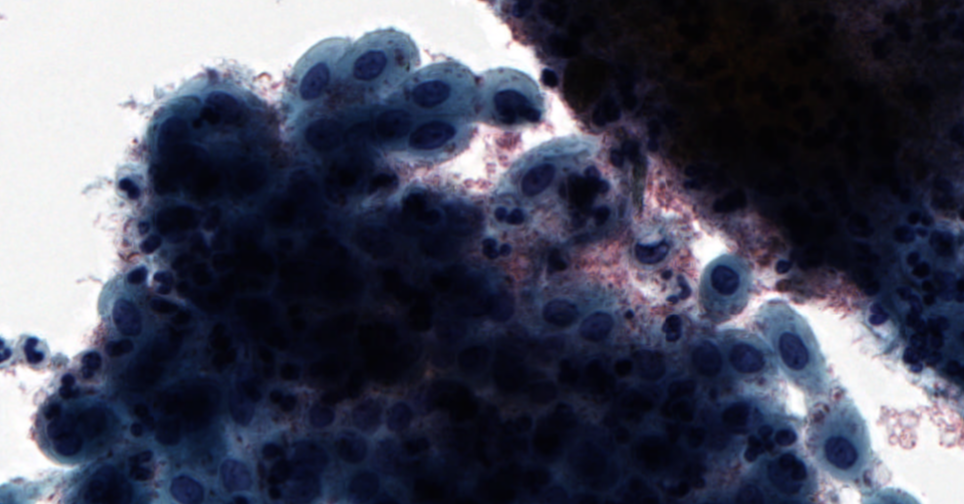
Gynecologic cytology (Pap test).
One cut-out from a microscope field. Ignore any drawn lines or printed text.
{"finding": "parabasal cell(s)", "category": "normal cellular component"}